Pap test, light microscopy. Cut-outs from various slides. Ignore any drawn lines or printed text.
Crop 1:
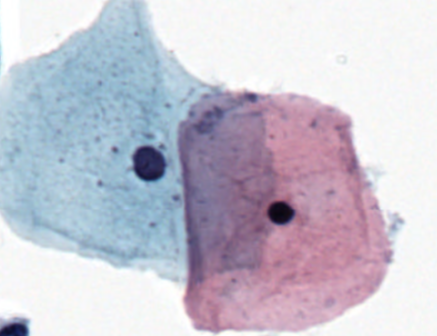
{"finding": "superficial squamous cell(s)", "category": "normal cellular component"}
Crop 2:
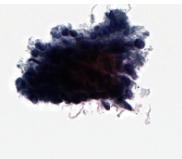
{"finding": "HSIL", "category": "epithelial cell abnormality, squamous"}
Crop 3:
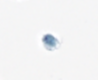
{"finding": "Trichomonas vaginalis", "category": "organism"}
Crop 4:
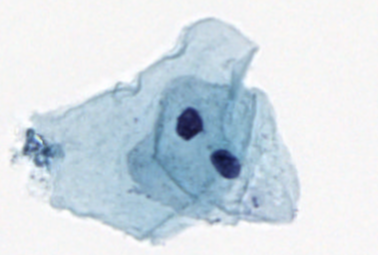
{"finding": "intermediate squamous cell(s)", "category": "normal cellular component"}
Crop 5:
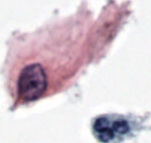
{"finding": "superficial squamous cell(s)", "category": "normal cellular component"}
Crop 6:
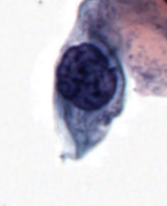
{"finding": "HSIL", "category": "epithelial cell abnormality, squamous"}
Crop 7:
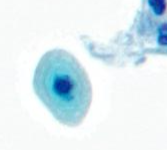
{"finding": "squamous metaplasia", "category": "non-neoplastic finding"}
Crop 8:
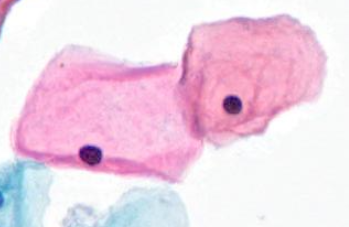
{"finding": "superficial squamous cell(s)", "category": "normal cellular component"}